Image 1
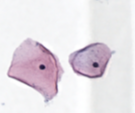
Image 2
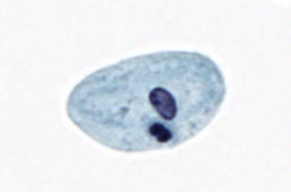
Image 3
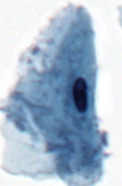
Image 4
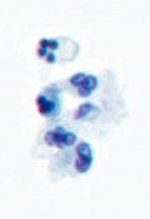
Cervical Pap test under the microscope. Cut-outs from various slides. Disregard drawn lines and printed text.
Image 1: superficial squamous cell(s)
Image 2: parabasal cell(s)
Image 3: superficial squamous cell(s)
Image 4: polymorphonuclear neutrophil(s)